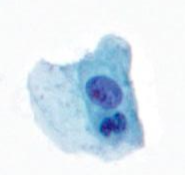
Cervical cytology, Papanicolaou stain.
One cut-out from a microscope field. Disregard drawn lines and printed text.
Finding: intermediate squamous cell(s)
Category: normal cellular component